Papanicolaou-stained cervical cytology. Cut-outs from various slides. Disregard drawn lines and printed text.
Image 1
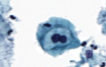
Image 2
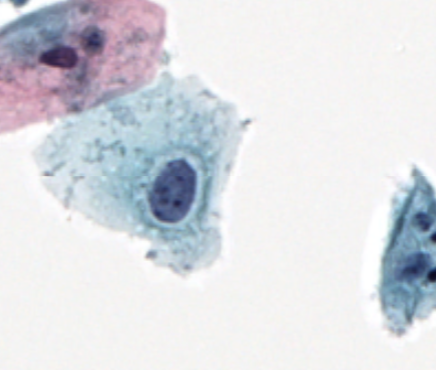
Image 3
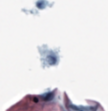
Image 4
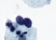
Image 1: LSIL
Image 2: intermediate squamous cell(s)
Image 3: Trichomonas vaginalis
Image 4: HSIL